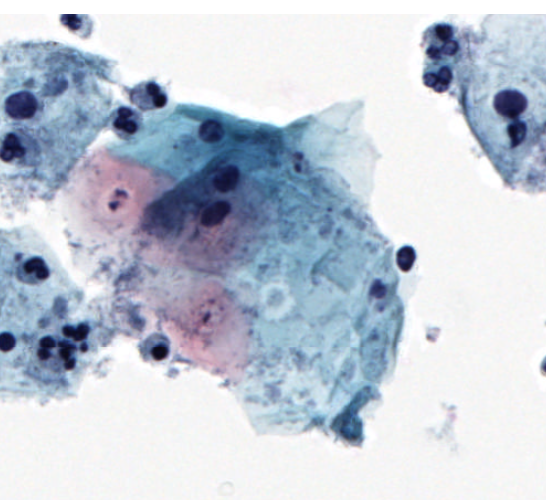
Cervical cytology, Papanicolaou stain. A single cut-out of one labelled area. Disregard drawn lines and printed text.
{"finding": "Gardnerella vaginalis", "category": "organism"}